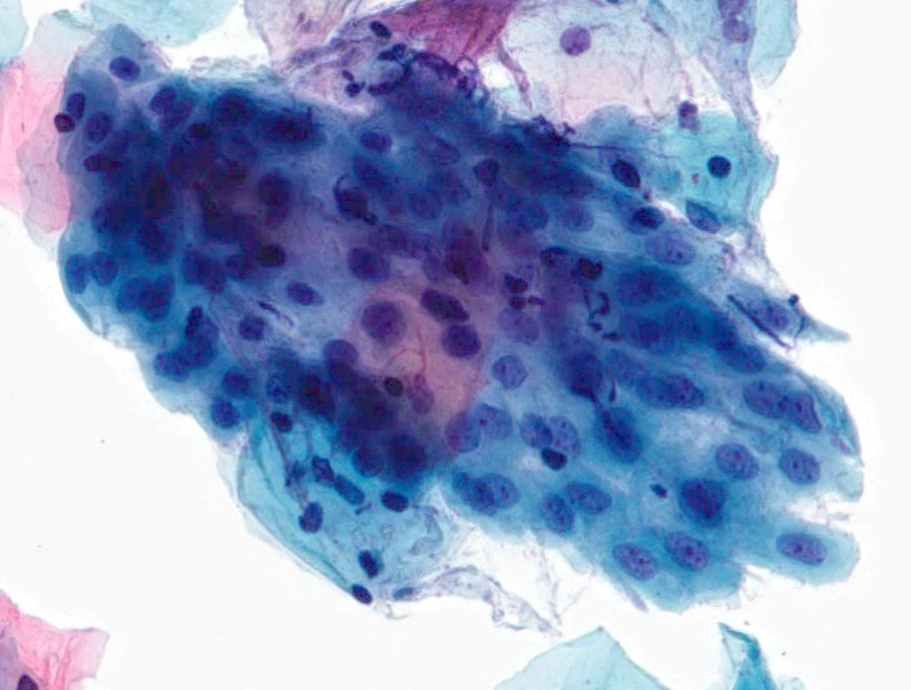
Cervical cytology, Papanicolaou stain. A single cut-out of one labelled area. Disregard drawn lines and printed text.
Squamous metaplasia.